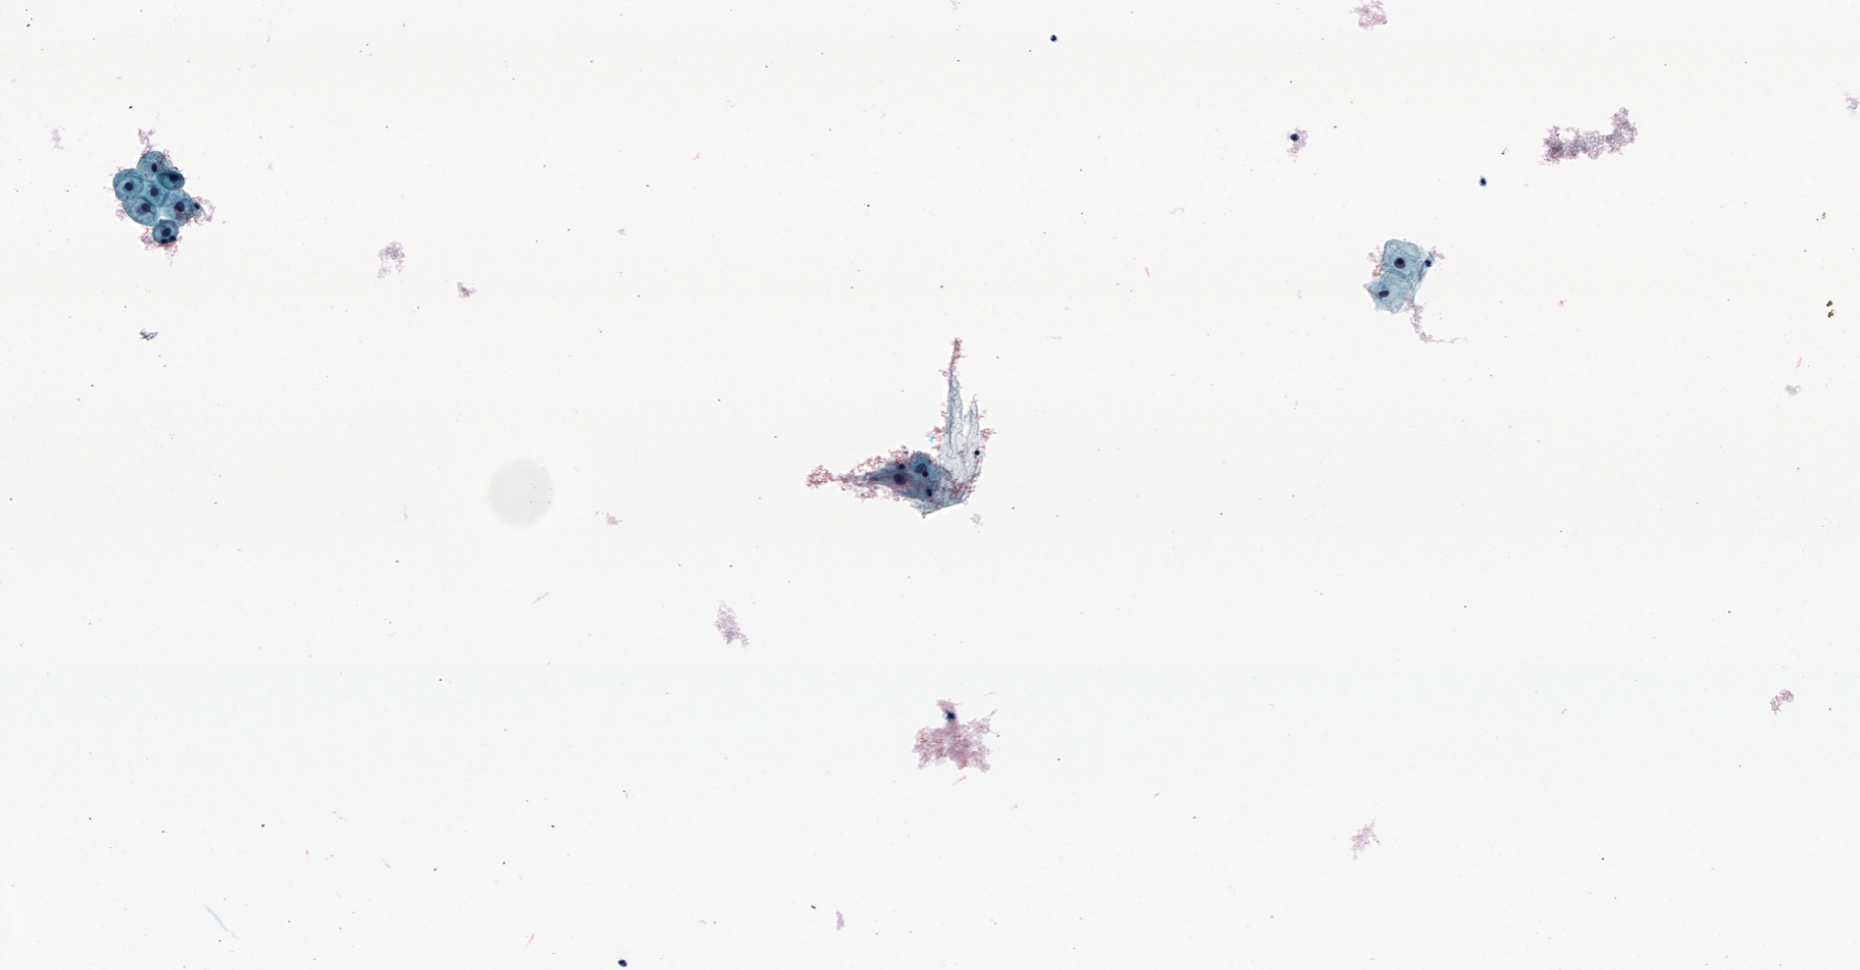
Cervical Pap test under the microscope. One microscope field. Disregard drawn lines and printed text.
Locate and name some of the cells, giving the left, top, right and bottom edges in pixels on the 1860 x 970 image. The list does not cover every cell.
1. Squamous metaplasia: left=100, top=124, right=240, bottom=260